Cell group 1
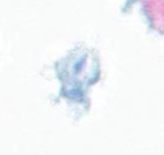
Gynecologic cytology (Pap test).
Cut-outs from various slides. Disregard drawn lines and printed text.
{"finding": "Trichomonas vaginalis", "category": "organism"}
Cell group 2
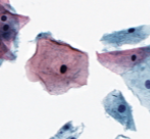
{"finding": "Gardnerella vaginalis", "category": "organism"}
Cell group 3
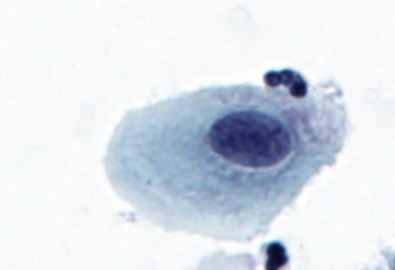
{"finding": "parabasal cell(s)", "category": "normal cellular component"}
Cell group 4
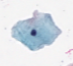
{"finding": "superficial squamous cell(s)", "category": "normal cellular component"}
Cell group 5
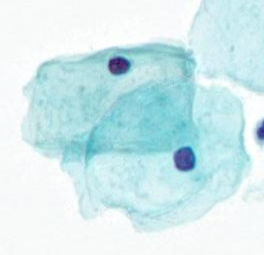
{"finding": "superficial squamous cell(s)", "category": "normal cellular component"}